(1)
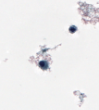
Pap test, light microscopy.
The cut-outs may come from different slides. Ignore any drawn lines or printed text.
Finding: Candida spp.
Category: organism
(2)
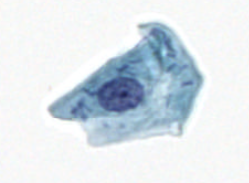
Finding: ASC-US
Category: epithelial cell abnormality, squamous
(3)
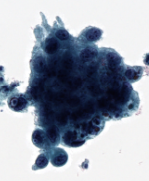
Finding: squamous cell carcinoma
Category: epithelial cell abnormality, squamous
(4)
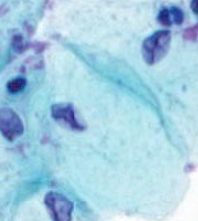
Finding: superficial squamous cell(s)
Category: normal cellular component